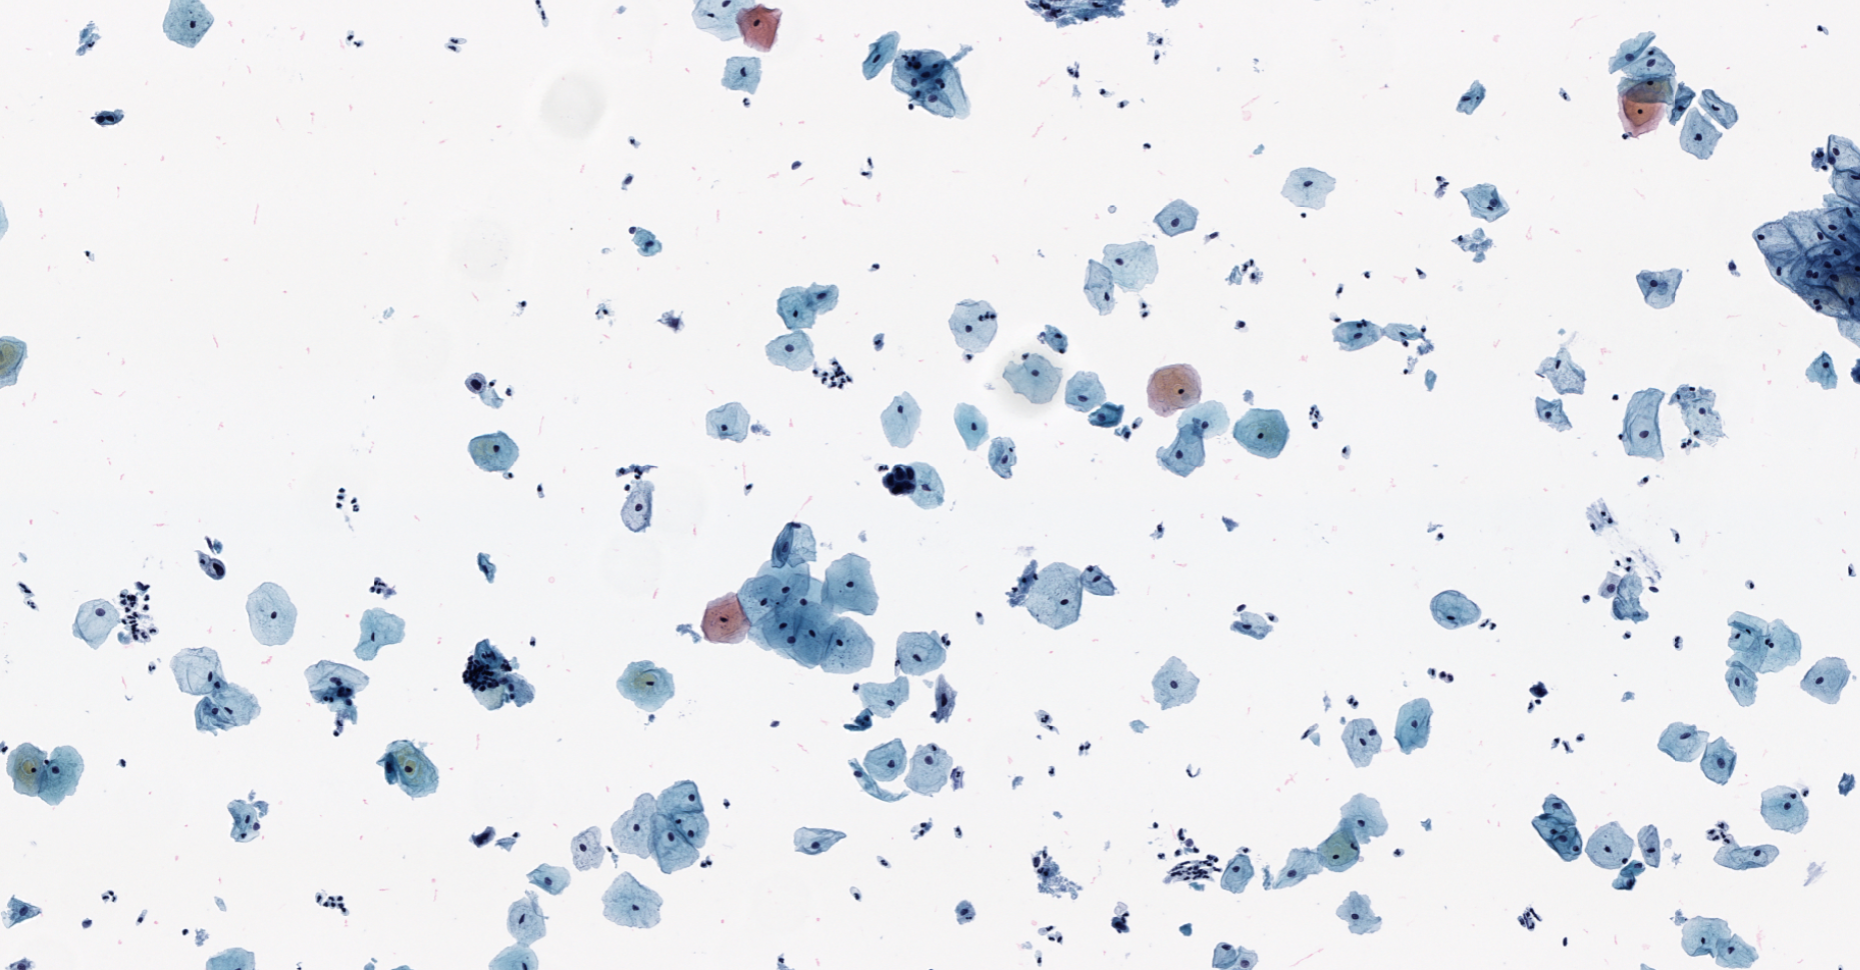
Papanicolaou-stained cervical cytology.
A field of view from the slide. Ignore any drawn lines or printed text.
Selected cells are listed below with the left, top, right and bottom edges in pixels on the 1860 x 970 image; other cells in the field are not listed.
HSIL at left=843, top=436, right=988, bottom=547